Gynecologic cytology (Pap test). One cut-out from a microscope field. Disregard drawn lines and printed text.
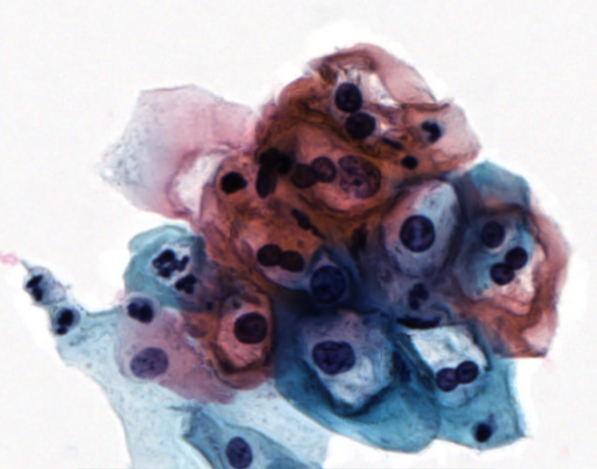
Finding: LSIL
Category: epithelial cell abnormality, squamous